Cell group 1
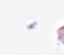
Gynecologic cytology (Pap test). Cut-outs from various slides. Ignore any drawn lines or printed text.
The finding here is Trichomonas vaginalis.
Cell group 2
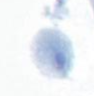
Trichomonas vaginalis.
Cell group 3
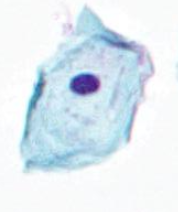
Read as superficial squamous cell(s).
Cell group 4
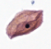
The finding here is superficial squamous cell(s).
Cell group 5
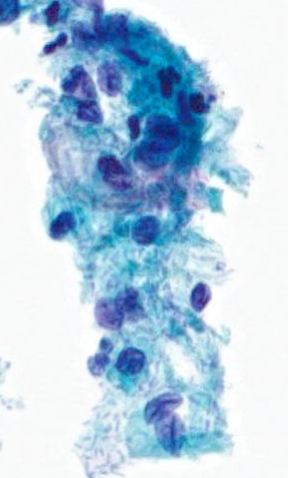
Intermediate squamous cell(s). Category: normal cellular component.
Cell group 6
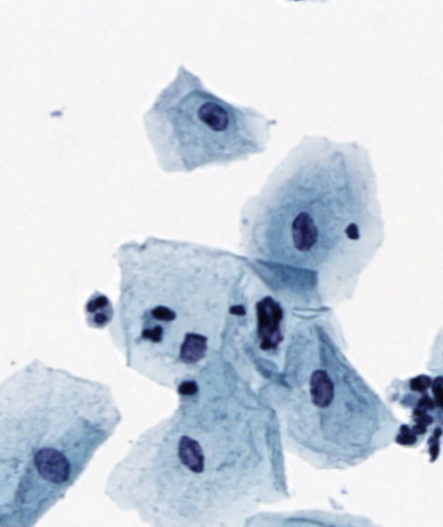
Read as intermediate squamous cell(s).
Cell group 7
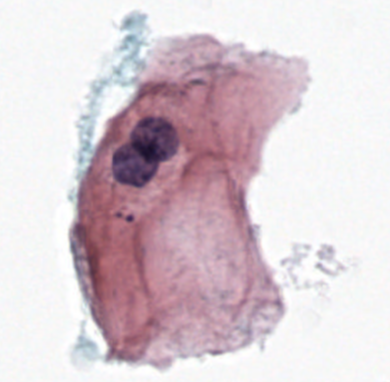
The finding here is ASC-US.
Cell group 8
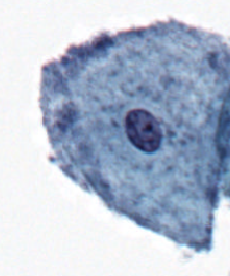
This shows Gardnerella vaginalis.